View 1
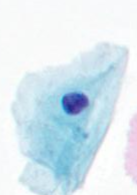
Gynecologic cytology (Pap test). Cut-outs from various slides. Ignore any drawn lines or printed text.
Intermediate squamous cell(s). Category: normal cellular component.
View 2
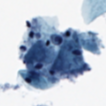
This shows shift in flora suggestive of bacterial vaginosis.
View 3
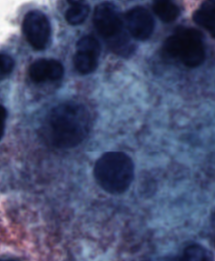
Shift in flora suggestive of bacterial vaginosis.
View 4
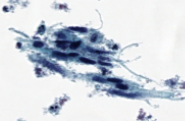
Squamous cell carcinoma.
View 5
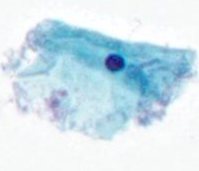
The finding here is superficial squamous cell(s).